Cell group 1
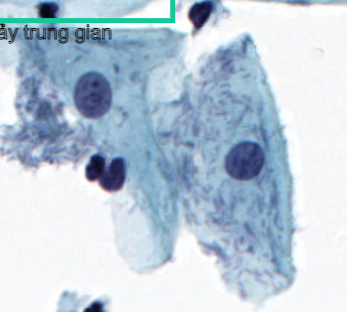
Cervical cytology, Papanicolaou stain.
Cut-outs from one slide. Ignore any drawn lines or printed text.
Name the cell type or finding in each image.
Interpretation: intermediate squamous cell(s).
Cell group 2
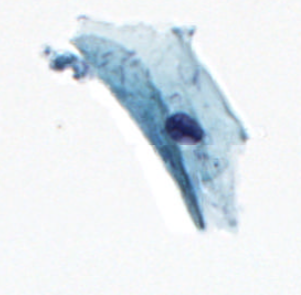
Seen here: intermediate squamous cell(s) (category: normal cellular component).
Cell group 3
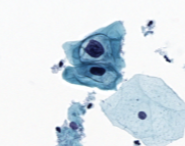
The finding here is low-grade squamous intraepithelial lesion (LSIL).
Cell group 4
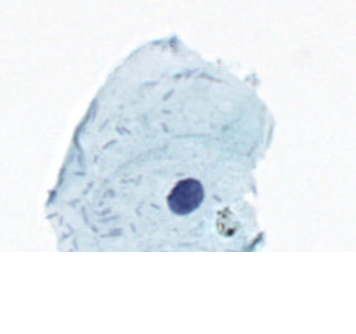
Interpretation: intermediate squamous cell(s).
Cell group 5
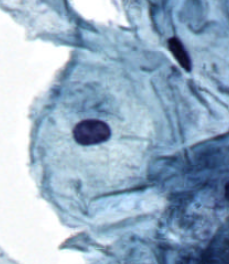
Read as intermediate squamous cell(s).